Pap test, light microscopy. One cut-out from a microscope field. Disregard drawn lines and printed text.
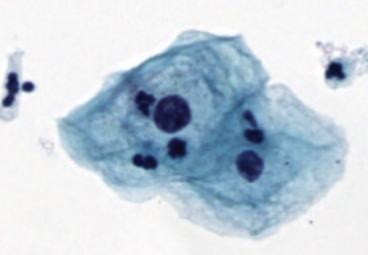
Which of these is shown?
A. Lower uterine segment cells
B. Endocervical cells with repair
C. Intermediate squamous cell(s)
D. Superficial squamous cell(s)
C. Intermediate squamous cell(s)